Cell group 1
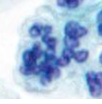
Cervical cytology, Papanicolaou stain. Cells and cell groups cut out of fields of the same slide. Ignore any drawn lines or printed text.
{"finding": "neutrophil(s)"}
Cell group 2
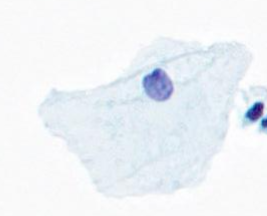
{"finding": "intermediate squamous cell(s)", "category": "normal cellular component"}
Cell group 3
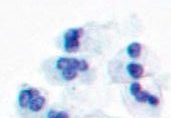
{"finding": "neutrophil(s)"}